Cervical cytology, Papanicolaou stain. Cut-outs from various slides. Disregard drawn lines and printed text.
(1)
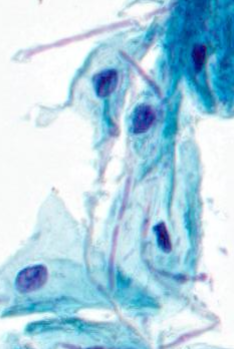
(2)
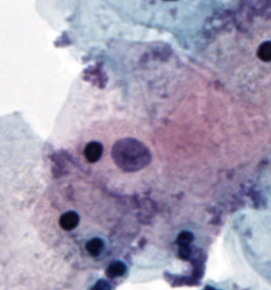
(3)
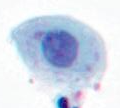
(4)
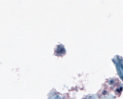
Image 1: Candida spp.
Image 2: intermediate squamous cell(s)
Image 3: parabasal cell(s)
Image 4: Trichomonas vaginalis